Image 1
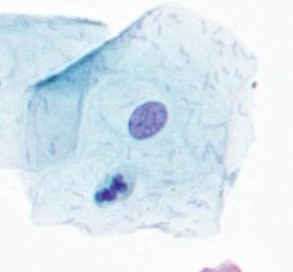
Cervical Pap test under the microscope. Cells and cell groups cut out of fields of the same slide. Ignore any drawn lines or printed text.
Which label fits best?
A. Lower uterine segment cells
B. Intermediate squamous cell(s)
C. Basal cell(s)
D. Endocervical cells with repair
B. Intermediate squamous cell(s)
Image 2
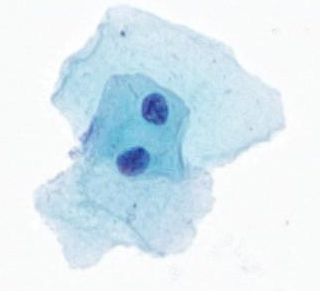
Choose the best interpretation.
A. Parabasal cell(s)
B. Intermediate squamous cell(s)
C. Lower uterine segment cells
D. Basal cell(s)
B. Intermediate squamous cell(s)